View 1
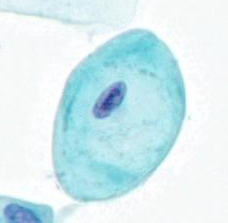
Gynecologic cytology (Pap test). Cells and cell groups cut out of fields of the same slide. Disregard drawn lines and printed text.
This shows parabasal cell(s).
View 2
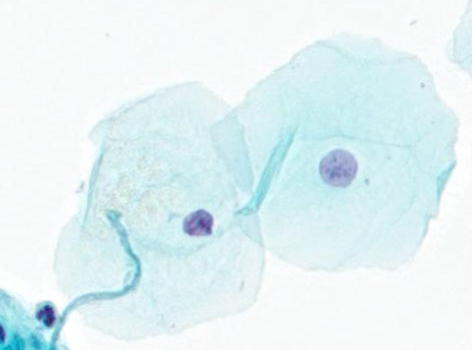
Seen here: intermediate squamous cell(s) (category: normal cellular component).
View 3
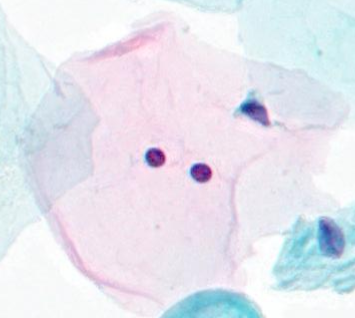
The finding here is superficial squamous cell(s).
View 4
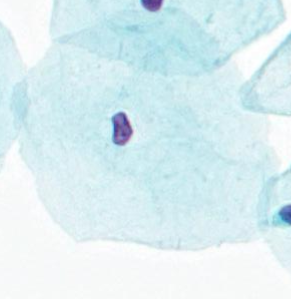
Seen here: intermediate squamous cell(s) (category: normal cellular component).
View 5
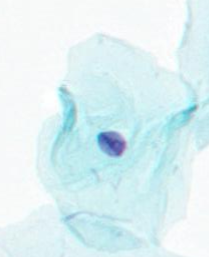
Intermediate squamous cell(s).